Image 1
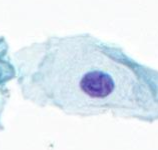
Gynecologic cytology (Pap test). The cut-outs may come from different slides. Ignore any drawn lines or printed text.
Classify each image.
Intermediate squamous cell(s).
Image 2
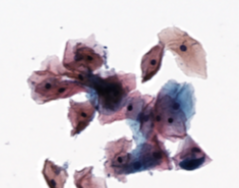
Fungal organisms morphologically consistent with Candida spp.
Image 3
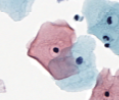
The finding here is superficial squamous cell(s).
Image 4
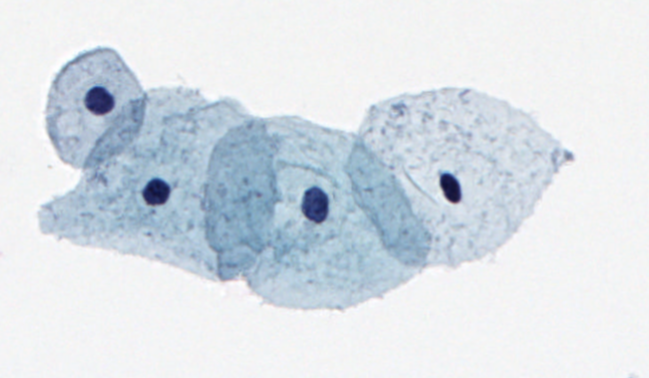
Read as superficial squamous cell(s).
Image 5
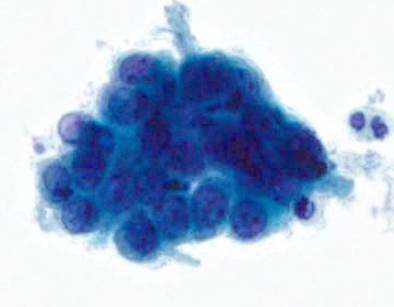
Endocervical glandular cell(s). Category: normal cellular component.
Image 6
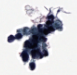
The finding here is HSIL.
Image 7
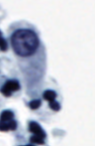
Seen here: endocervical glandular cell(s) (category: normal cellular component).
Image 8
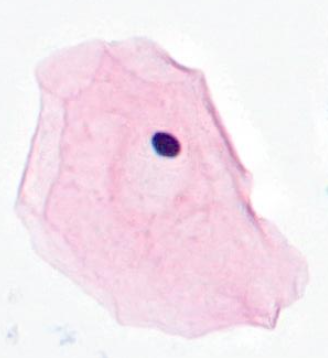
Interpretation: superficial squamous cell(s).